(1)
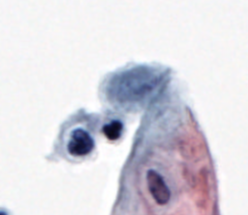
Cervical Pap test under the microscope.
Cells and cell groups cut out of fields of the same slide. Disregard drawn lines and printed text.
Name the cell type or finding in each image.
Interpretation: Trichomonas vaginalis.
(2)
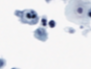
Read as Trichomonas vaginalis.